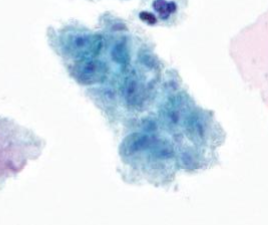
Cervical cytology, Papanicolaou stain.
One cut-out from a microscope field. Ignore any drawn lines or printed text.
Seen here: Trichomonas vaginalis (category: organism).